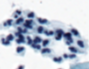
Pap test, light microscopy.
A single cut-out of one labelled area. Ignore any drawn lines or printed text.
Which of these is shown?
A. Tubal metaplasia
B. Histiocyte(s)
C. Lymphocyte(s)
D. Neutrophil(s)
D. Neutrophil(s)